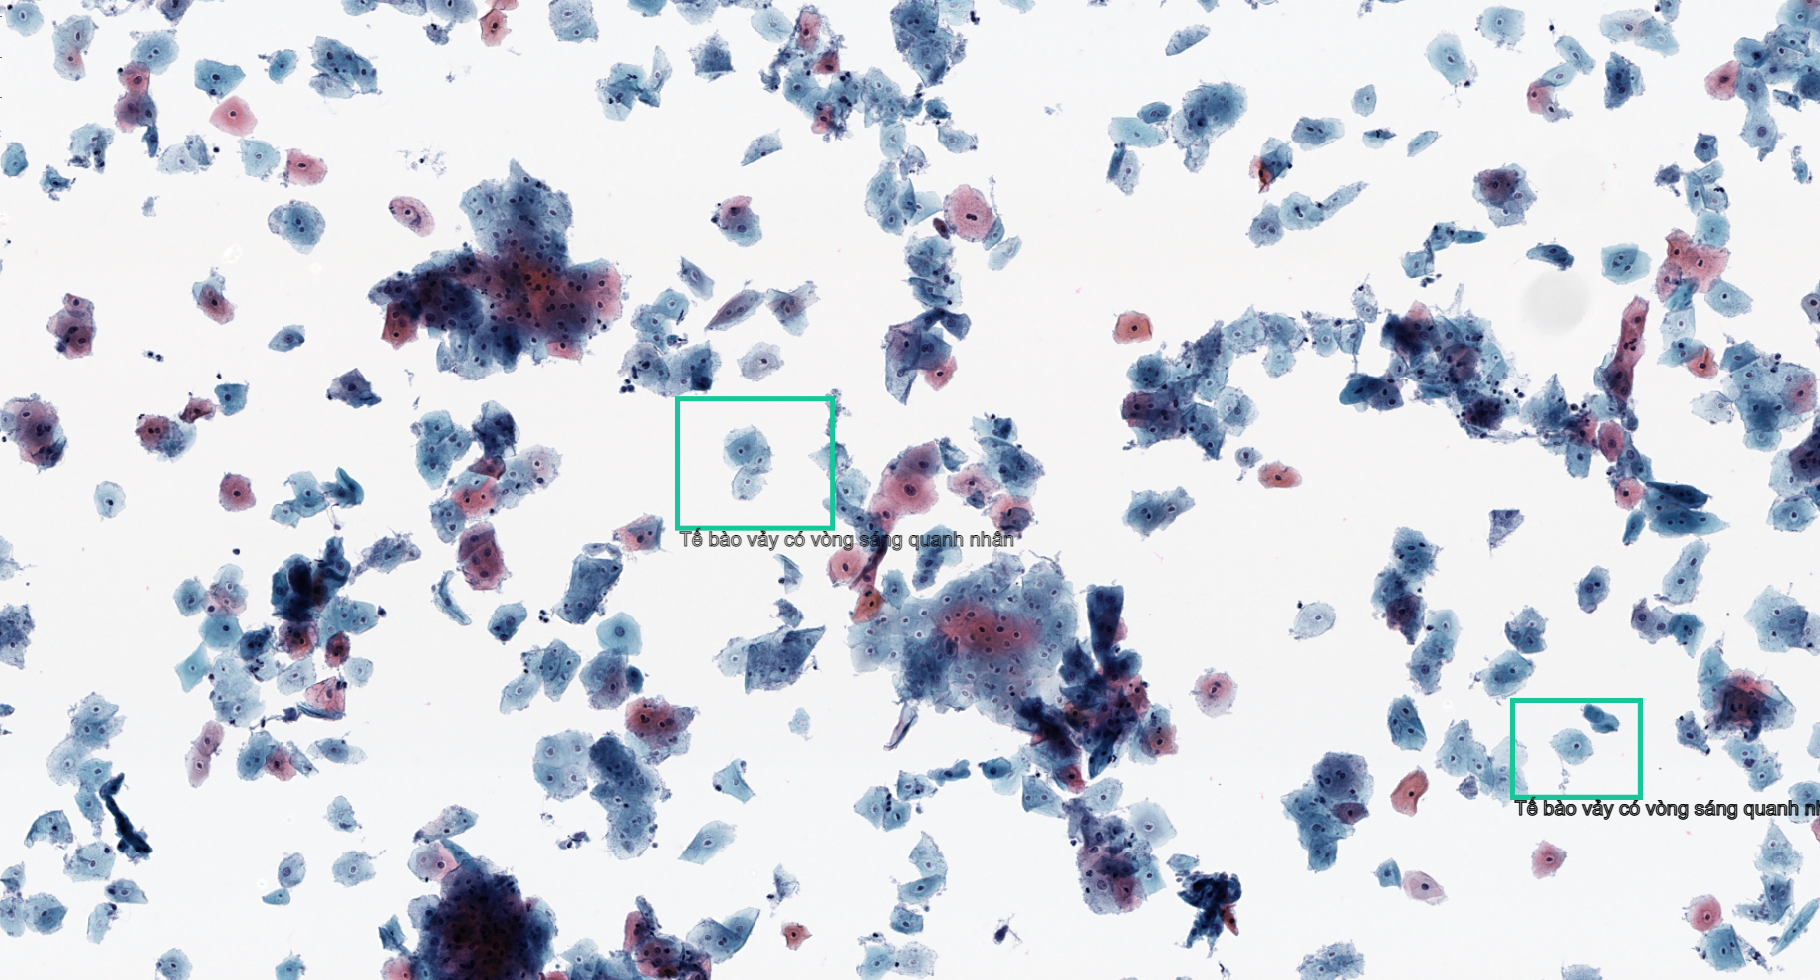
Gynecologic cytology (Pap test).
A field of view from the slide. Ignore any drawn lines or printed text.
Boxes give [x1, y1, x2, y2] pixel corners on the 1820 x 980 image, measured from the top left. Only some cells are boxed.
1. Squamous cell(s) with a perinuclear halo: [298, 821, 405, 917]
2. Squamous cell(s) with a perinuclear halo: [632, 221, 754, 333]
3. Squamous cell(s) with a perinuclear halo: [677, 399, 833, 528]
4. Squamous cell(s) with a perinuclear halo: [831, 819, 1011, 959]
5. Squamous cell(s) with a perinuclear halo: [1381, 0, 1520, 128]
6. Squamous cell(s) with a perinuclear halo: [1512, 700, 1640, 797]